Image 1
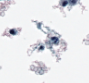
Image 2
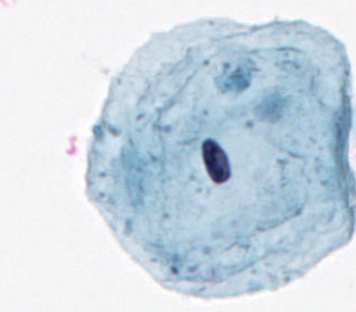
Papanicolaou-stained cervical cytology.
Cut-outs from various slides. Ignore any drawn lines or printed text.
Image 1: Candida spp.
Image 2: intermediate squamous cell(s)